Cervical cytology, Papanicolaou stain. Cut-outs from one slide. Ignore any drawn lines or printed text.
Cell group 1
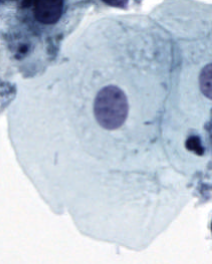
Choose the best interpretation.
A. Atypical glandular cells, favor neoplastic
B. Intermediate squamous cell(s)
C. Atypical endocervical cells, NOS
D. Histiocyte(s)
B. Intermediate squamous cell(s)
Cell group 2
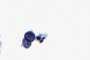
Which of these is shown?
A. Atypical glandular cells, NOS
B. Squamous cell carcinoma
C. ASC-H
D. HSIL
D. HSIL
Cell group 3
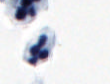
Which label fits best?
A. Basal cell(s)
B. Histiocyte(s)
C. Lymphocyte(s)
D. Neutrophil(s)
D. Neutrophil(s)